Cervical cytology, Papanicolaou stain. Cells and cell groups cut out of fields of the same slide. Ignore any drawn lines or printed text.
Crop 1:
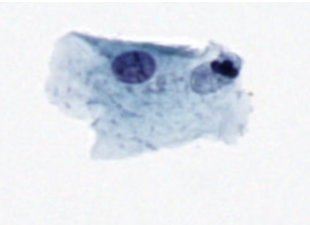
This shows intermediate squamous cell(s).
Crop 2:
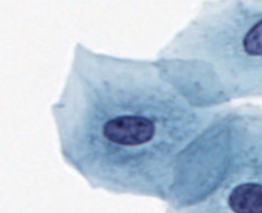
The finding here is intermediate squamous cell(s).
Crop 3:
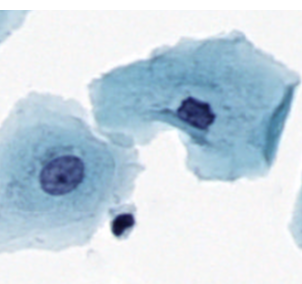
This shows intermediate squamous cell(s).
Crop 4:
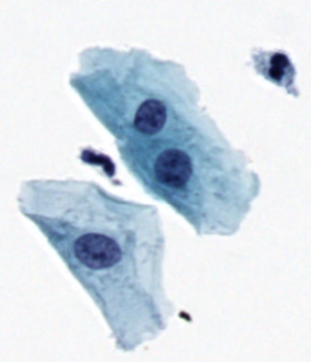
Seen here: intermediate squamous cell(s) (category: normal cellular component).
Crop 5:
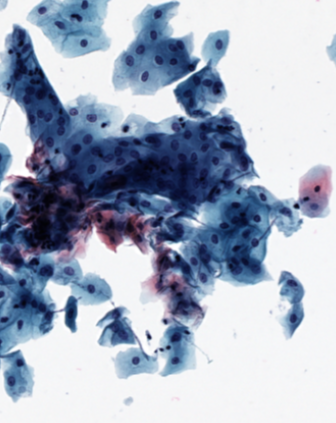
Interpretation: Candida spp.